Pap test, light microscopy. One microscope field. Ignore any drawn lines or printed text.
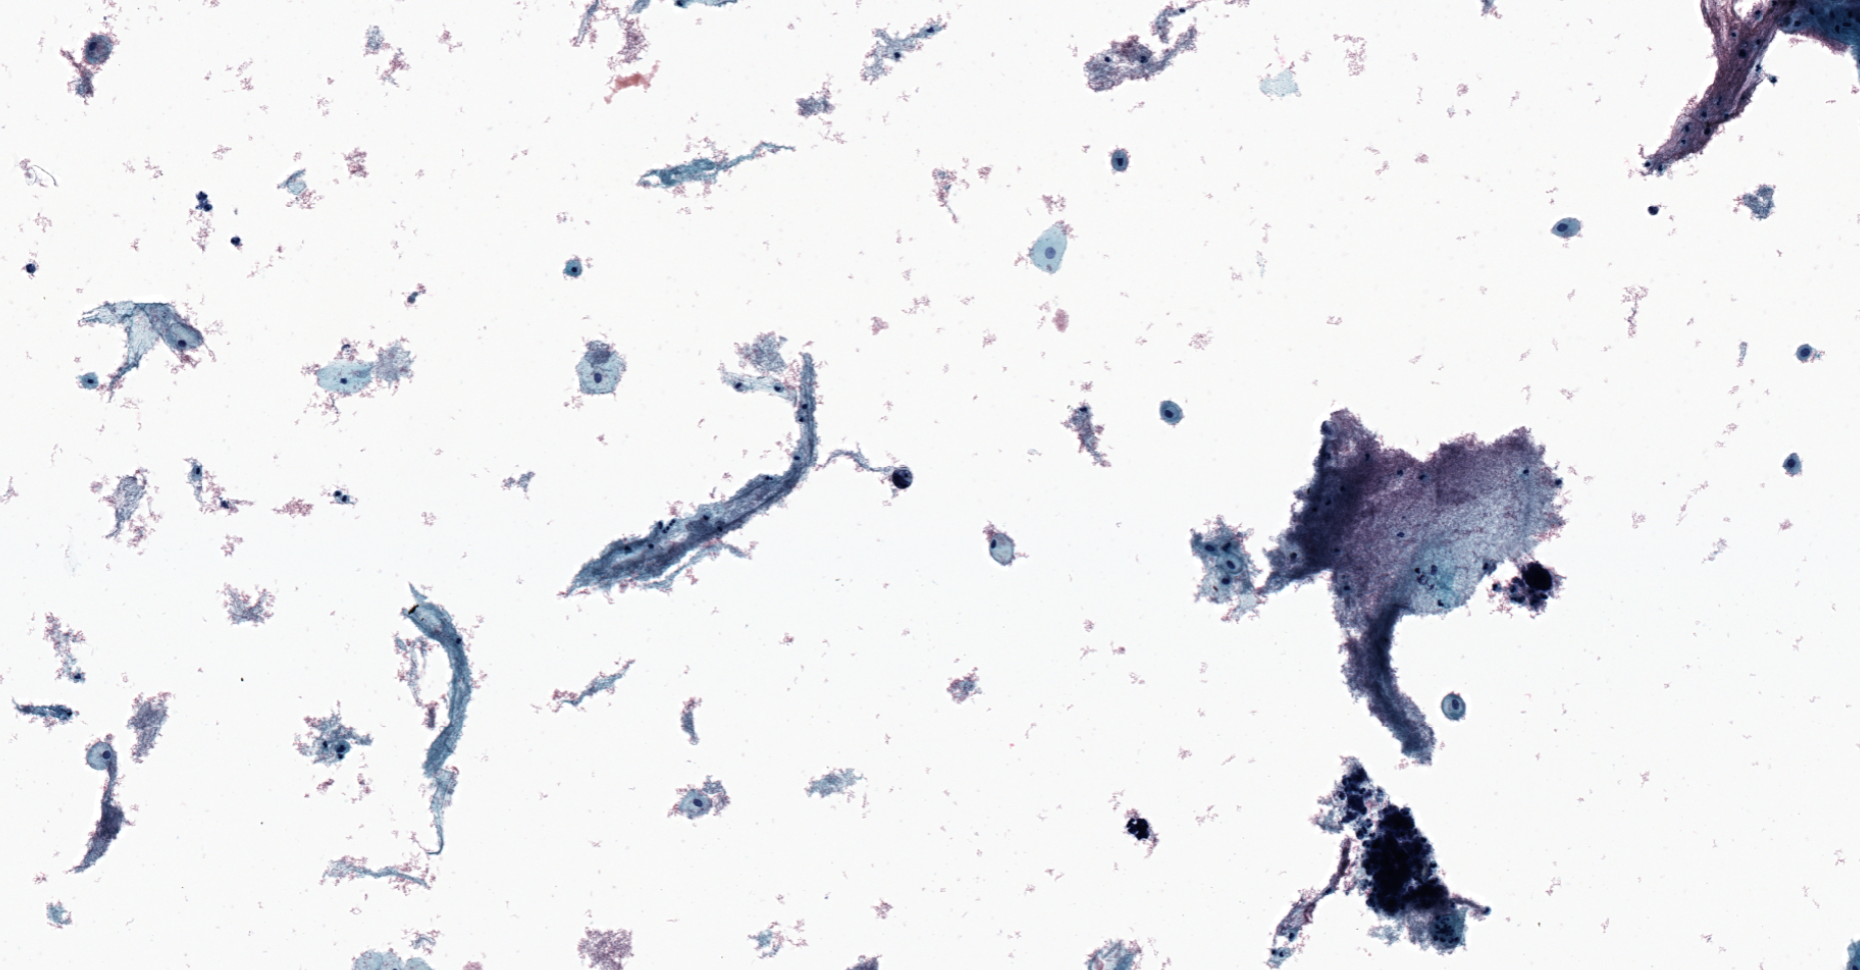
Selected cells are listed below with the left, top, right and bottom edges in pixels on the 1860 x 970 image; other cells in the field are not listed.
1. Squamous metaplasia: left=315, top=720, right=376, bottom=773
2. Squamous metaplasia: left=542, top=238, right=601, bottom=293
3. Atypical glandular cells, not otherwise specified (AGC-NOS): left=787, top=399, right=964, bottom=517
4. Squamous metaplasia: left=1099, top=128, right=1161, bottom=208
5. Squamous metaplasia: left=1145, top=372, right=1222, bottom=441
6. Squamous metaplasia: left=1484, top=174, right=1619, bottom=296
7. Squamous metaplasia: left=1775, top=449, right=1824, bottom=509
8. Squamous metaplasia: left=1784, top=333, right=1829, bottom=397